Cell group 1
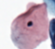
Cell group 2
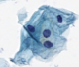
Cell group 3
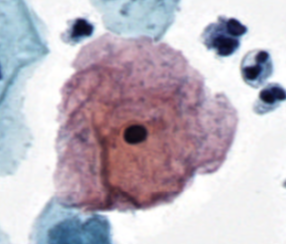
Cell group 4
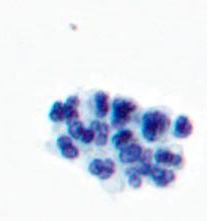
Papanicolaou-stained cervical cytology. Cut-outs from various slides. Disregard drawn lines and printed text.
Cell group 1: superficial squamous cell(s)
Cell group 2: ASC-US
Cell group 3: superficial squamous cell(s)
Cell group 4: polymorphonuclear neutrophil(s)